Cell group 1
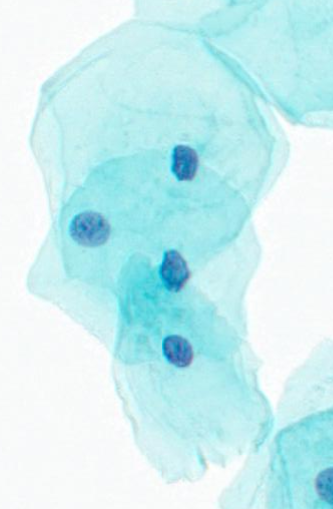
Gynecologic cytology (Pap test).
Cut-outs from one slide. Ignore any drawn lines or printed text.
This shows intermediate squamous cell(s).
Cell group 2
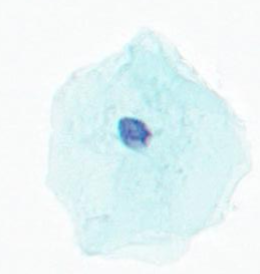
Interpretation: intermediate squamous cell(s).
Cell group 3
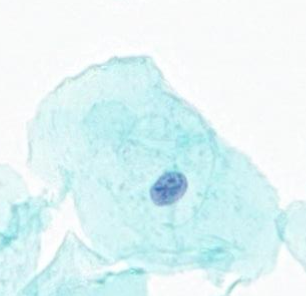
Read as intermediate squamous cell(s).
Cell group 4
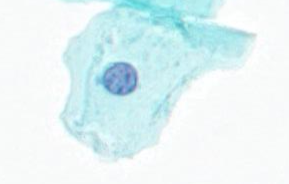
Interpretation: intermediate squamous cell(s).
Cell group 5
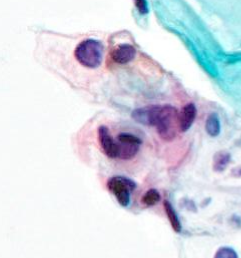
Read as low-grade squamous intraepithelial lesion (LSIL).
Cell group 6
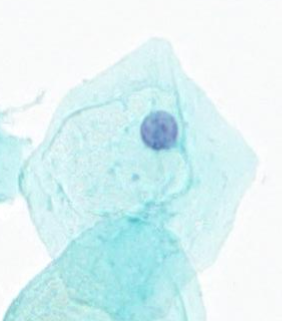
This shows intermediate squamous cell(s).
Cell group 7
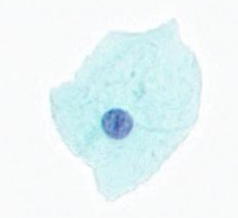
Intermediate squamous cell(s). Category: normal cellular component.
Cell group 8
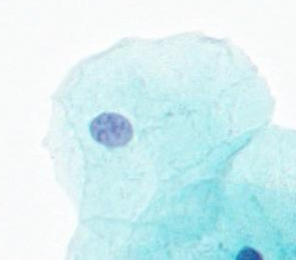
Interpretation: intermediate squamous cell(s).